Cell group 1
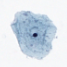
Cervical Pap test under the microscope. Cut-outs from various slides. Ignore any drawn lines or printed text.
{"finding": "superficial squamous cell(s)", "category": "normal cellular component"}
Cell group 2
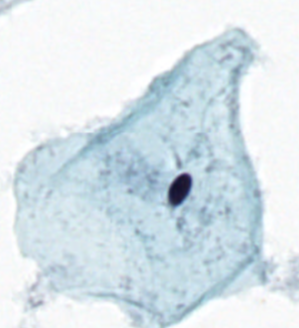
{"finding": "superficial squamous cell(s)", "category": "normal cellular component"}
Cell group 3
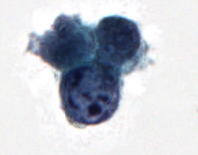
{"finding": "HSIL", "category": "epithelial cell abnormality, squamous"}
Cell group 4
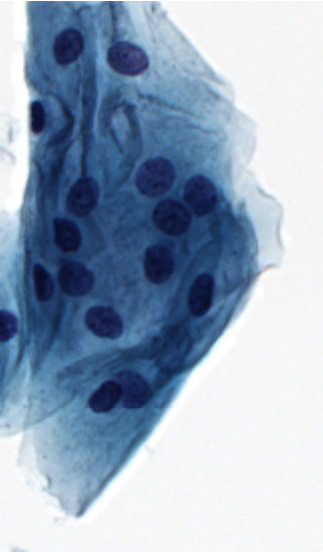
{"finding": "intermediate squamous cell(s)", "category": "normal cellular component"}
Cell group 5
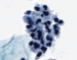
{"finding": "neutrophil(s)"}